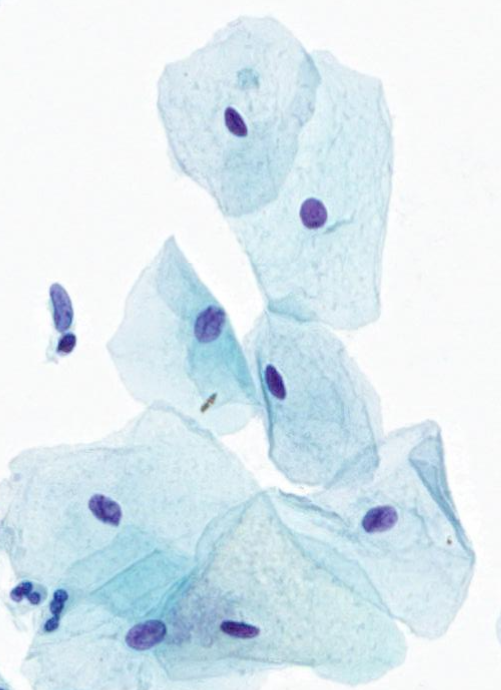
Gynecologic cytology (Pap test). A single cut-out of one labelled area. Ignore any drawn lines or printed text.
The finding here is intermediate squamous cell(s).